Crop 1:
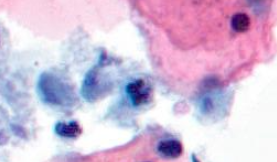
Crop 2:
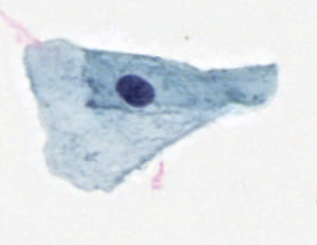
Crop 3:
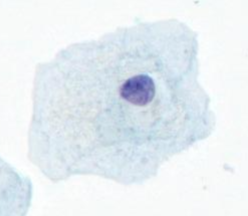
Cervical Pap test under the microscope.
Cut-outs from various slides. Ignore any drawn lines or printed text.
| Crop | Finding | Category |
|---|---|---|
| 1 | Trichomonas vaginalis | organism |
| 2 | intermediate squamous cell(s) | normal cellular component |
| 3 | intermediate squamous cell(s) | normal cellular component |